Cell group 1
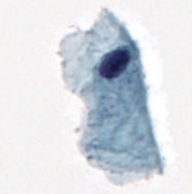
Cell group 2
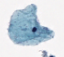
Cervical Pap test under the microscope.
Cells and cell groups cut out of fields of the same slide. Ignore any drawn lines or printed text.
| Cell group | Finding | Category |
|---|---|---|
| 1 | intermediate squamous cell(s) | normal cellular component |
| 2 | intermediate squamous cell(s) | normal cellular component |